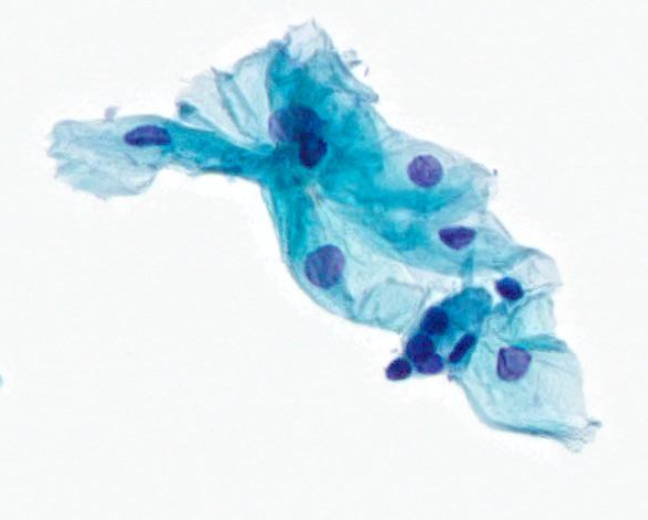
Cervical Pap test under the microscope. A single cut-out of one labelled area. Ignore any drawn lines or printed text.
Seen here: intermediate squamous cell(s) (category: normal cellular component).